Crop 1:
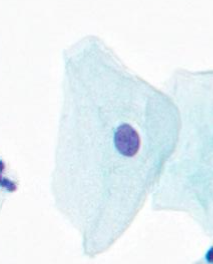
Gynecologic cytology (Pap test).
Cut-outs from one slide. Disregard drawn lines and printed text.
This shows intermediate squamous cell(s).
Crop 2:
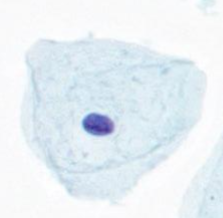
Intermediate squamous cell(s).
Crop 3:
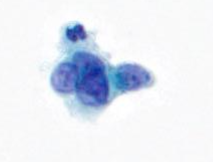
This shows atypical endocervical cells, favor neoplastic.
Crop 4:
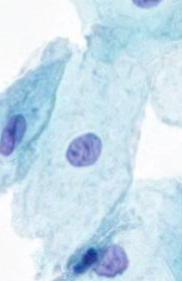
The finding here is intermediate squamous cell(s).
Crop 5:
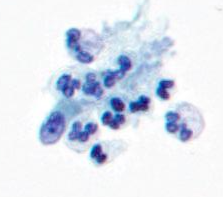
This shows polymorphonuclear neutrophil(s).
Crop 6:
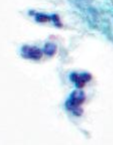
The finding here is polymorphonuclear neutrophil(s).